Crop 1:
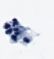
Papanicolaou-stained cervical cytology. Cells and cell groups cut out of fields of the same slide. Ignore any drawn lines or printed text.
Read as neutrophil(s).
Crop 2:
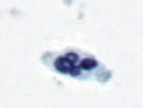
Neutrophil(s).